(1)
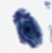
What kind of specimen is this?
Gynecologic cytology (Pap test).
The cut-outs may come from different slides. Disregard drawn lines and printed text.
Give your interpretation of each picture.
Interpretation: shift in flora suggestive of bacterial vaginosis.
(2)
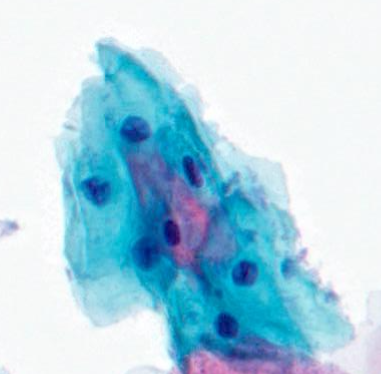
Interpretation: intermediate squamous cell(s).
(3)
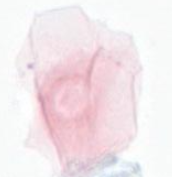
The finding here is superficial squamous cell(s).
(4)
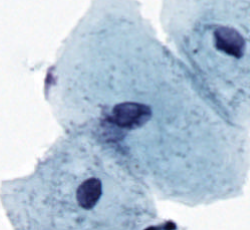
Interpretation: intermediate squamous cell(s).
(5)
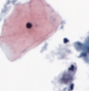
Seen here: superficial squamous cell(s) (category: normal cellular component).